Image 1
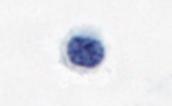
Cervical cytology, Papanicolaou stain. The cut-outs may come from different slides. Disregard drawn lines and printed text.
This shows histiocyte(s).
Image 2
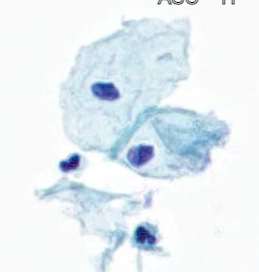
Read as ASC-US.
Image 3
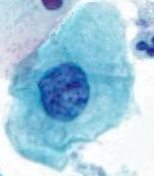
Read as low-grade squamous intraepithelial lesion (LSIL).
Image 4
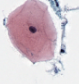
The finding here is superficial squamous cell(s).
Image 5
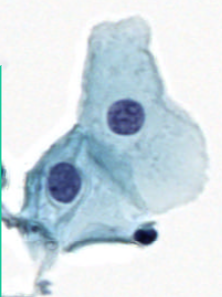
The finding here is ASC-US.
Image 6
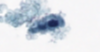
Read as squamous metaplasia.
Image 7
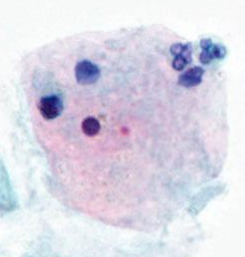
Read as superficial squamous cell(s).
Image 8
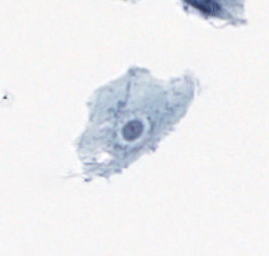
Squamous cell(s) with a perinuclear halo.